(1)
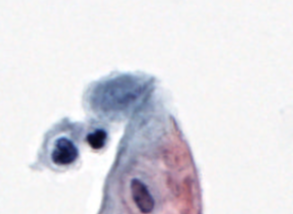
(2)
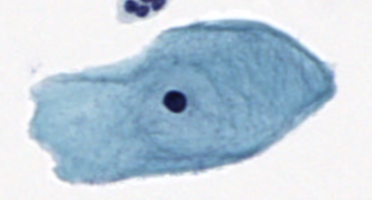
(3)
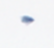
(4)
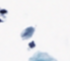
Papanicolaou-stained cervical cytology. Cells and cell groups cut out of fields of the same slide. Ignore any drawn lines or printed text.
Image 1: Trichomonas vaginalis
Image 2: superficial squamous cell(s)
Image 3: Trichomonas vaginalis
Image 4: Trichomonas vaginalis